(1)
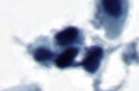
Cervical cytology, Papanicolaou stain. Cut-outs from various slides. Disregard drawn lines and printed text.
Finding: polymorphonuclear neutrophil(s)
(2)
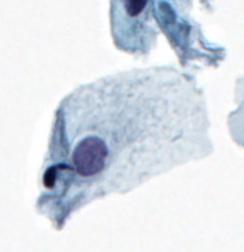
Finding: intermediate squamous cell(s)
Category: normal cellular component
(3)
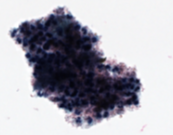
Finding: polymorphonuclear neutrophil(s)
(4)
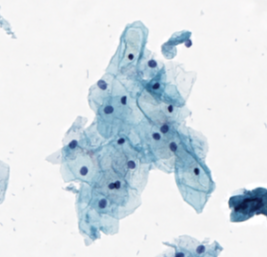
Finding: intermediate squamous cell(s)
Category: normal cellular component
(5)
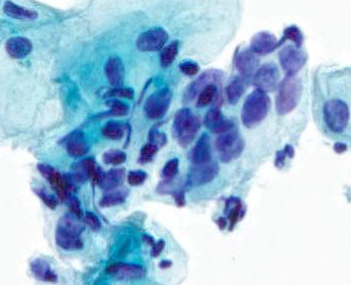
Finding: ASC-US
Category: epithelial cell abnormality, squamous
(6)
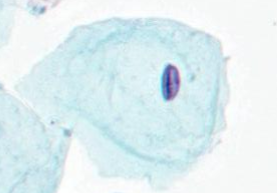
Finding: intermediate squamous cell(s)
Category: normal cellular component